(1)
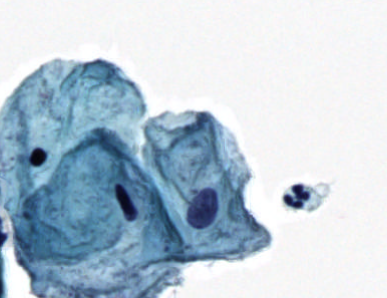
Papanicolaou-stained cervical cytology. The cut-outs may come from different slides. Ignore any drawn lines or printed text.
Finding: intermediate squamous cell(s)
Category: normal cellular component
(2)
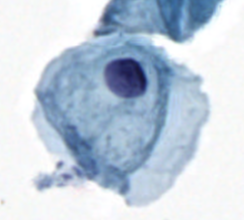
Finding: intermediate squamous cell(s)
Category: normal cellular component
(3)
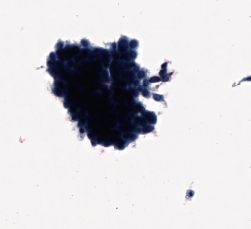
Finding: ASC-H
Category: epithelial cell abnormality, squamous